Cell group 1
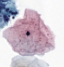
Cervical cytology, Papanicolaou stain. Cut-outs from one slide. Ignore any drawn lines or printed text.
Superficial squamous cell(s). Category: normal cellular component.
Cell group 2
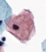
This shows superficial squamous cell(s).
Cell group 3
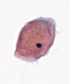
Superficial squamous cell(s).